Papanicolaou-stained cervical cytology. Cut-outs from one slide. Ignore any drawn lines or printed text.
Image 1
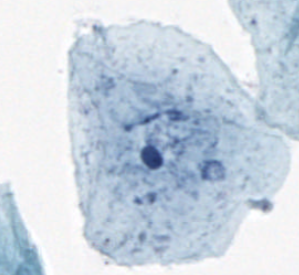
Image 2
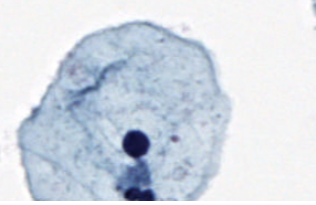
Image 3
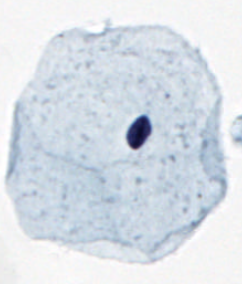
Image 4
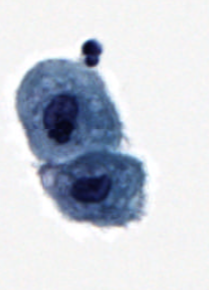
Image 1: intermediate squamous cell(s)
Image 2: superficial squamous cell(s)
Image 3: superficial squamous cell(s)
Image 4: parabasal cell(s)